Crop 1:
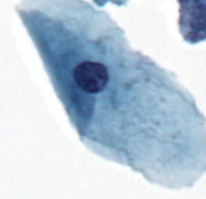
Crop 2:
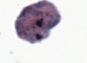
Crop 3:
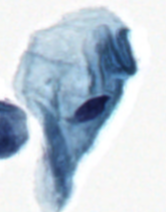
Pap test, light microscopy.
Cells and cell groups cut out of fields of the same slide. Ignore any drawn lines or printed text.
Crop 1: intermediate squamous cell(s)
Crop 2: superficial squamous cell(s)
Crop 3: superficial squamous cell(s)